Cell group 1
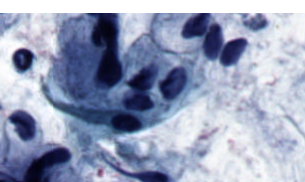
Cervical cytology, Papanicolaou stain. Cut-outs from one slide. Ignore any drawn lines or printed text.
Finding: intermediate squamous cell(s)
Category: normal cellular component
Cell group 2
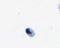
Finding: polymorphonuclear neutrophil(s)
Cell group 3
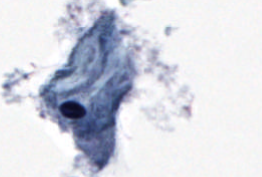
Finding: intermediate squamous cell(s)
Category: normal cellular component